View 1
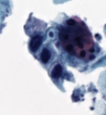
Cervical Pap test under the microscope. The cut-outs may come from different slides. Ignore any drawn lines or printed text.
Atypical squamous cells, cannot exclude HSIL (ASC-H). Category: epithelial cell abnormality, squamous.
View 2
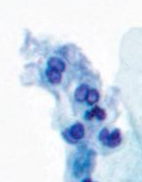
This shows neutrophil(s).
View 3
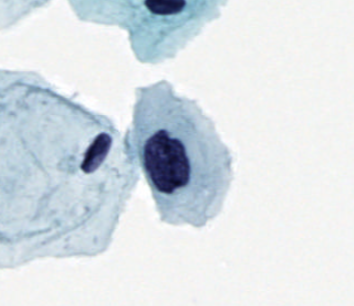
Atypical squamous cells, cannot exclude HSIL (ASC-H).